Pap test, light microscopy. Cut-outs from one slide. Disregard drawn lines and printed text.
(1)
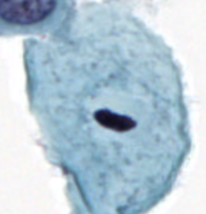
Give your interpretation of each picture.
This shows superficial squamous cell(s).
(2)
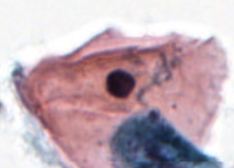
This shows superficial squamous cell(s).
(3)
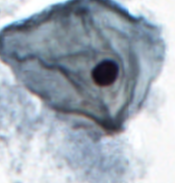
Superficial squamous cell(s).
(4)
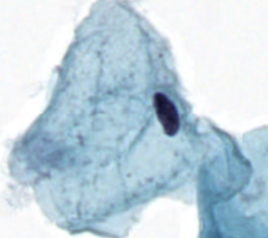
Seen here: superficial squamous cell(s) (category: normal cellular component).
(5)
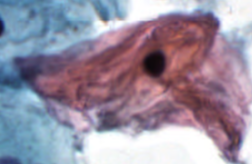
This shows superficial squamous cell(s).